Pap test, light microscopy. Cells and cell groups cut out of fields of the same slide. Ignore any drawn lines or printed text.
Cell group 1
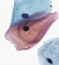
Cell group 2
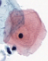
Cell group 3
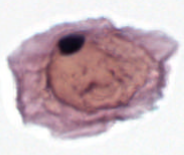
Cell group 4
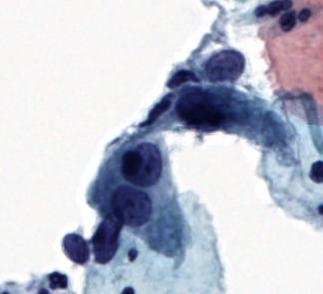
Cell group 1: superficial squamous cell(s)
Cell group 2: superficial squamous cell(s)
Cell group 3: superficial squamous cell(s)
Cell group 4: ASC-H